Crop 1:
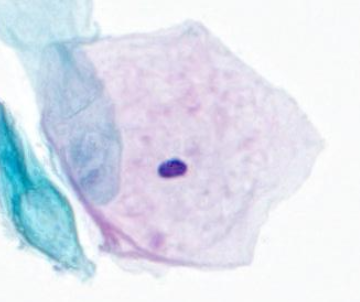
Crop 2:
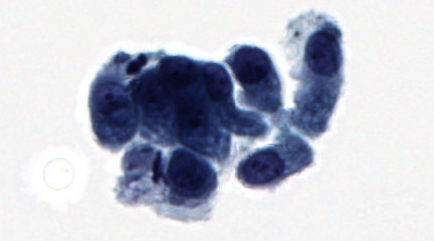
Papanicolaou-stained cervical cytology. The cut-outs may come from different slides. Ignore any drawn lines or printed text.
{"crop_1": "superficial squamous cell(s)", "crop_2": "endocervical cell(s)"}